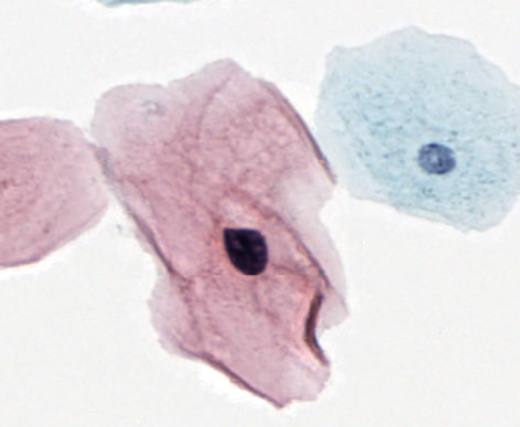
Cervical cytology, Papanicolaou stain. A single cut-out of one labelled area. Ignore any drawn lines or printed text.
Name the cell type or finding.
Read as superficial squamous cell(s).